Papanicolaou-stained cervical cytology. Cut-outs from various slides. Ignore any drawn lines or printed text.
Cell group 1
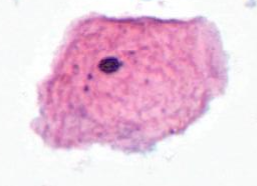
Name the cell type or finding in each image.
Interpretation: superficial squamous cell(s).
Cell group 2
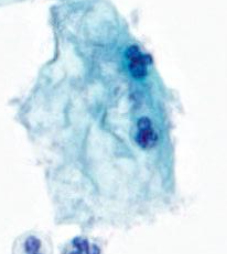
Seen here: superficial squamous cell(s) (category: normal cellular component).
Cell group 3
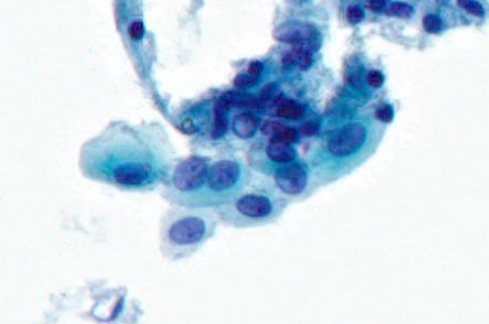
Parabasal cell(s).
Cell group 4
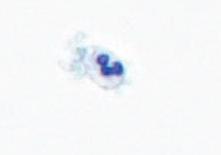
The finding here is polymorphonuclear neutrophil(s).
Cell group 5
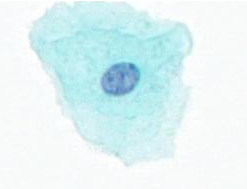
This shows intermediate squamous cell(s).
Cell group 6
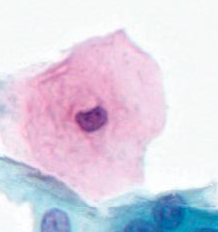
Interpretation: keratotic change.
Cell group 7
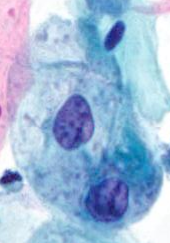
Interpretation: LSIL.
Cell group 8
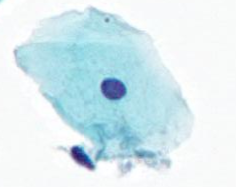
Intermediate squamous cell(s). Category: normal cellular component.